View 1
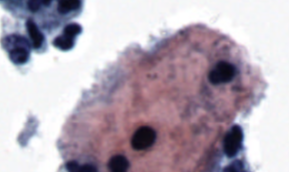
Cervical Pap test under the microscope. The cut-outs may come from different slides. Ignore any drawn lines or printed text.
Finding: Gardnerella vaginalis (shift in flora suggestive of bacterial vaginosis)
Category: organism
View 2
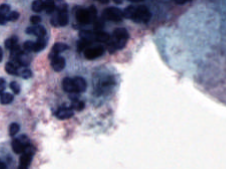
Finding: Trichomonas vaginalis
Category: organism
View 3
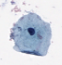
Finding: intermediate squamous cell(s)
Category: normal cellular component
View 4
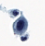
Finding: ASC-H
Category: epithelial cell abnormality, squamous